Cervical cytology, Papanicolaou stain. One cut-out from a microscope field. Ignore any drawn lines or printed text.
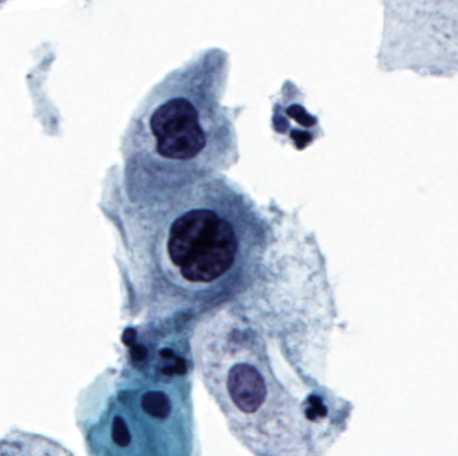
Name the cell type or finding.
Seen here: high-grade squamous intraepithelial lesion (HSIL) (category: epithelial cell abnormality, squamous).